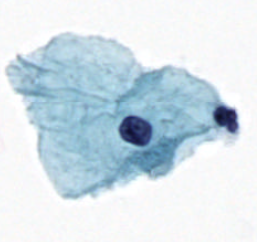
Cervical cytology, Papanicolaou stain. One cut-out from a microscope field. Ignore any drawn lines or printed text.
Finding: intermediate squamous cell(s)
Category: normal cellular component